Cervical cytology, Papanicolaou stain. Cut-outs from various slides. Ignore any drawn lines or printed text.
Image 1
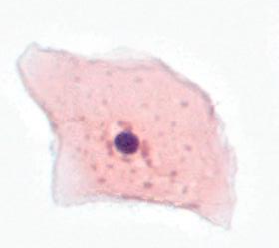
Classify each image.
Seen here: superficial squamous cell(s) (category: normal cellular component).
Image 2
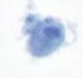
Read as Trichomonas vaginalis.
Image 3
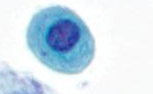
Read as squamous metaplasia.
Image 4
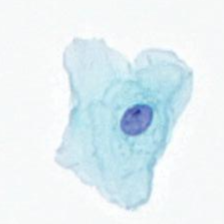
Interpretation: intermediate squamous cell(s).
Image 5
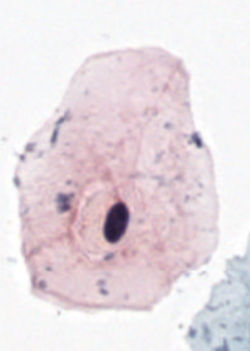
Interpretation: superficial squamous cell(s).
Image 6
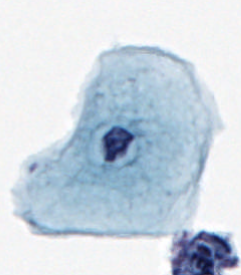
This shows superficial squamous cell(s).